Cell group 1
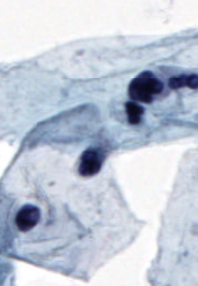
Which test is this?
Cervical Pap test under the microscope.
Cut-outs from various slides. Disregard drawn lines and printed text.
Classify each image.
The finding here is superficial squamous cell(s).
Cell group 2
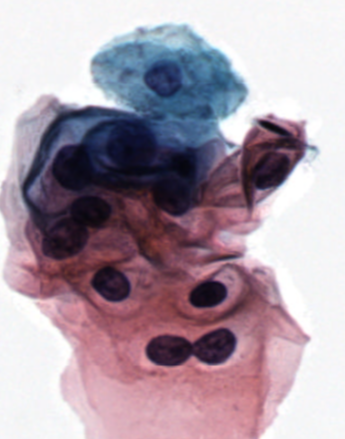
The finding here is LSIL.
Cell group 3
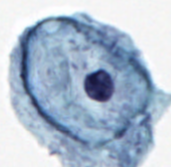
Interpretation: pregnancy-associated change.
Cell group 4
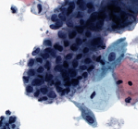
Endocervical cell(s).
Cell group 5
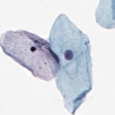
Read as intermediate squamous cell(s).
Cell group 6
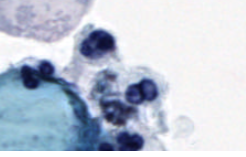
Polymorphonuclear neutrophil(s).